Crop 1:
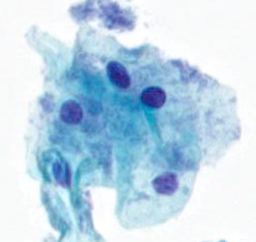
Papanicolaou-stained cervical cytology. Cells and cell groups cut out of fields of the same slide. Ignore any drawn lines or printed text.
This shows Gardnerella vaginalis (shift in flora suggestive of bacterial vaginosis).
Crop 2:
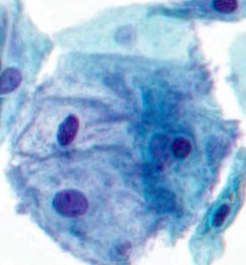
Seen here: Gardnerella vaginalis (shift in flora suggestive of bacterial vaginosis) (category: organism).
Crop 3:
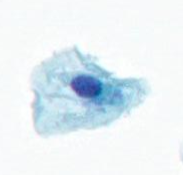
Seen here: intermediate squamous cell(s) (category: normal cellular component).
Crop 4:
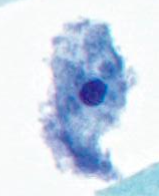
The finding here is Gardnerella vaginalis (shift in flora suggestive of bacterial vaginosis).
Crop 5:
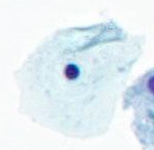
Seen here: superficial squamous cell(s) (category: normal cellular component).